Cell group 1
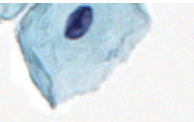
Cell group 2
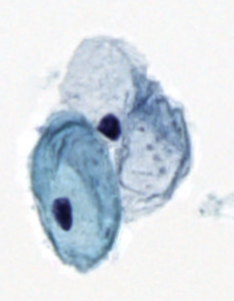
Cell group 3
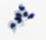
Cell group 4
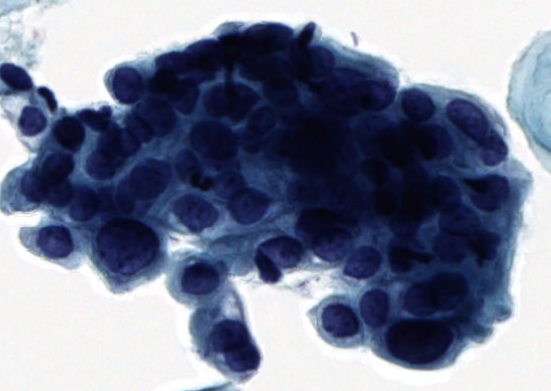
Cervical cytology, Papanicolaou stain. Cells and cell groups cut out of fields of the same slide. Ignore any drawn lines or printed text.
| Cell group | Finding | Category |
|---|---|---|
| 1 | intermediate squamous cell(s) | normal cellular component |
| 2 | intermediate squamous cell(s) | normal cellular component |
| 3 | neutrophil(s) | - |
| 4 | high-grade squamous intraepithelial lesion (HSIL) | epithelial cell abnormality, squamous |